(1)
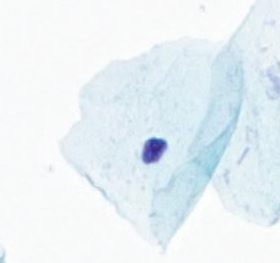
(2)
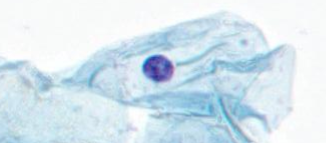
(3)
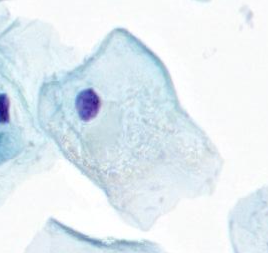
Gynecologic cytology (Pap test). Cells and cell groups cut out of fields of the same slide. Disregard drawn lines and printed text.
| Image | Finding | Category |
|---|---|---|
| 1 | ASC-US | epithelial cell abnormality, squamous |
| 2 | low-grade squamous intraepithelial lesion (LSIL) | epithelial cell abnormality, squamous |
| 3 | ASC-US | epithelial cell abnormality, squamous |